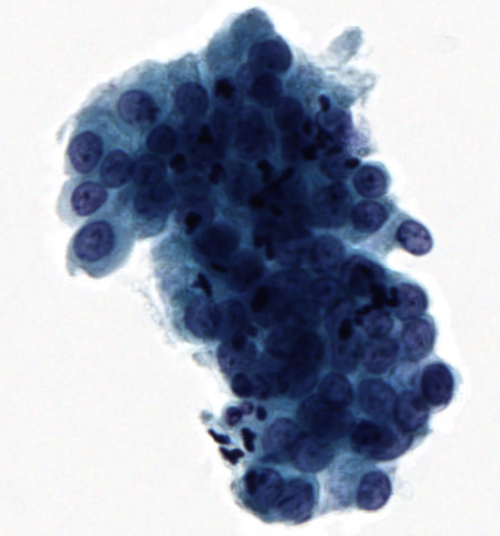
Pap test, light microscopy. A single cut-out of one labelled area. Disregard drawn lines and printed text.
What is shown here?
Squamous metaplasia.